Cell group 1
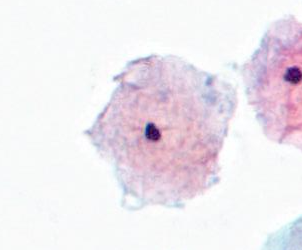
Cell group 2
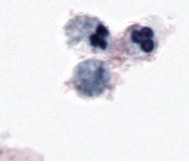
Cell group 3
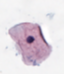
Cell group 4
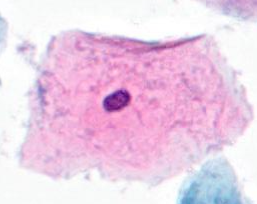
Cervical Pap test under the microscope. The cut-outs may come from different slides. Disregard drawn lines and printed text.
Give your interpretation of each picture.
Cell group 1: superficial squamous cell(s)
Cell group 2: Trichomonas vaginalis
Cell group 3: superficial squamous cell(s)
Cell group 4: superficial squamous cell(s)